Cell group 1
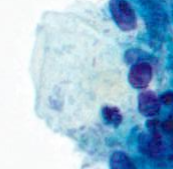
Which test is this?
Papanicolaou-stained cervical cytology.
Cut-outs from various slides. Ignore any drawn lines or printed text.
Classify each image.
This shows superficial squamous cell(s).
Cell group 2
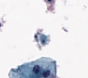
Interpretation: Trichomonas vaginalis.